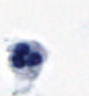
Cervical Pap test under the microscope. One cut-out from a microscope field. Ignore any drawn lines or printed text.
Interpretation: polymorphonuclear neutrophil(s).